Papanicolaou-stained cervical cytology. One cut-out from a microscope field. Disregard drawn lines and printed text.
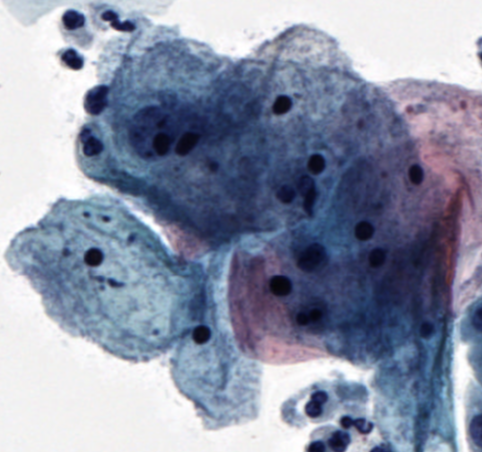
Superficial squamous cell(s).